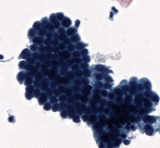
Papanicolaou-stained cervical cytology.
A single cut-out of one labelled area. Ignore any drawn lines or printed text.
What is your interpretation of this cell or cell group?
This shows endocervical glandular cell(s).